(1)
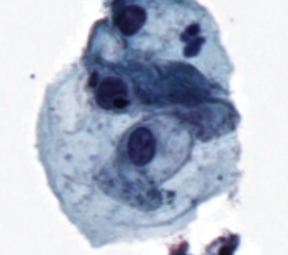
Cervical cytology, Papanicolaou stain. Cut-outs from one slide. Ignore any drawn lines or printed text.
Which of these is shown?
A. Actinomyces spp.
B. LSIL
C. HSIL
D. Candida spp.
B. LSIL
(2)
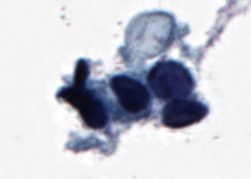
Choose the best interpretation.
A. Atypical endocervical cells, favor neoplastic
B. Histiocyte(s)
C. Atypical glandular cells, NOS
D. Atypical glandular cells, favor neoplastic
C. Atypical glandular cells, NOS
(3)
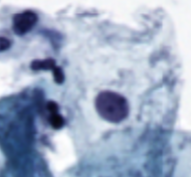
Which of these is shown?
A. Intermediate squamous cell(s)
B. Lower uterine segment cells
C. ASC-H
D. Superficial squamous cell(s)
A. Intermediate squamous cell(s)